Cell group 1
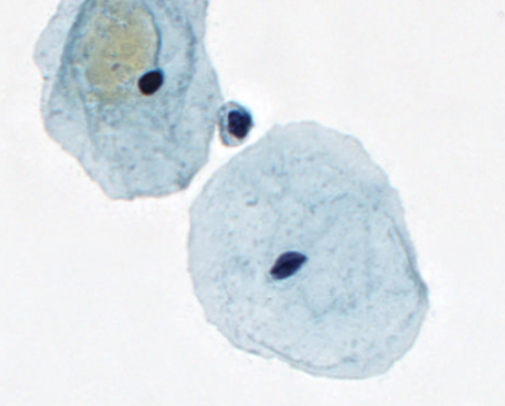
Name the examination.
Papanicolaou-stained cervical cytology.
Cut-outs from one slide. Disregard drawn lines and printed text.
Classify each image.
This shows superficial squamous cell(s).
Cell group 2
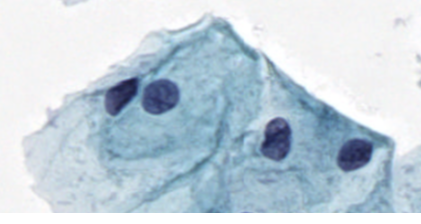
Seen here: intermediate squamous cell(s) (category: normal cellular component).
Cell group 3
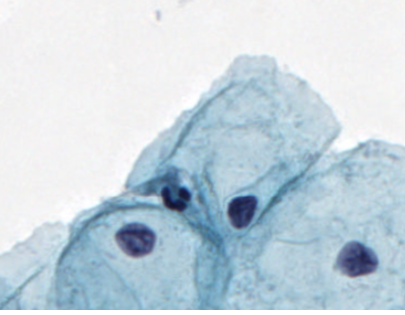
Interpretation: intermediate squamous cell(s).
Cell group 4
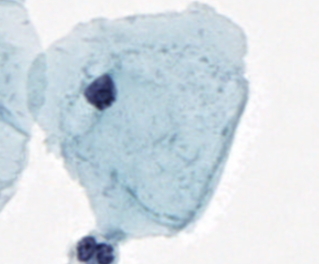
The finding here is intermediate squamous cell(s).
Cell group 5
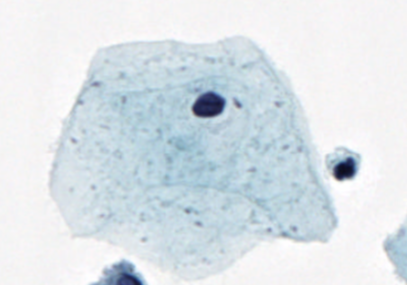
Superficial squamous cell(s).